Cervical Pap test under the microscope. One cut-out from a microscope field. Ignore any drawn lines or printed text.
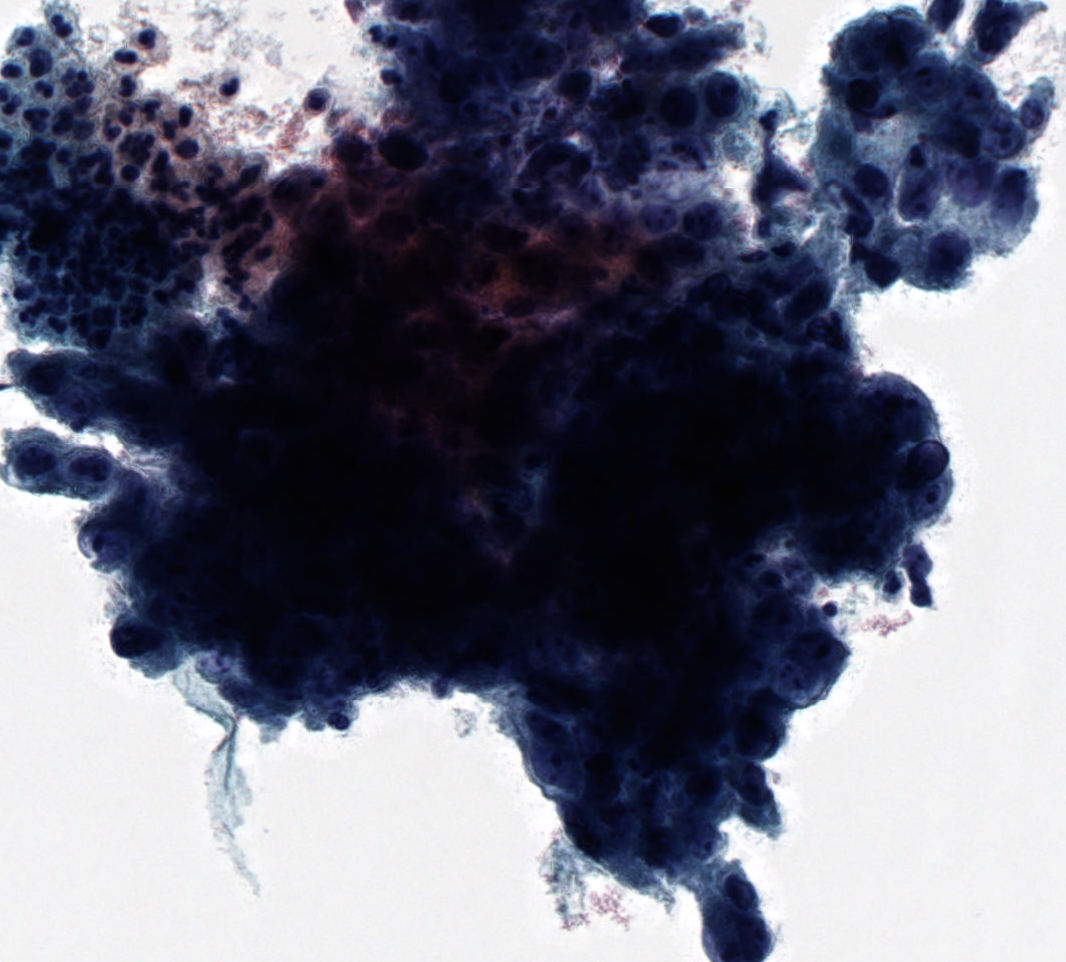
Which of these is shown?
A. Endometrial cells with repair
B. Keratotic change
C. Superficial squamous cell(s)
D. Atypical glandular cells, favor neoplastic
D. Atypical glandular cells, favor neoplastic